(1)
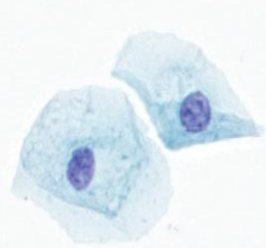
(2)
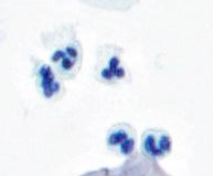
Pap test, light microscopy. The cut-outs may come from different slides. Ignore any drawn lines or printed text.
{"image_1": "intermediate squamous cell(s)", "image_2": "neutrophil(s)"}